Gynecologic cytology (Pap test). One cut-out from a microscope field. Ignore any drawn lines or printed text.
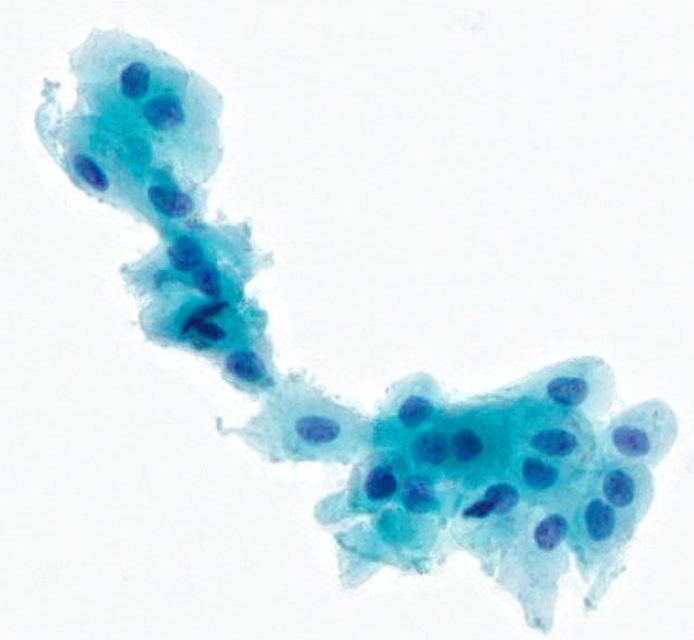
{"finding": "squamous metaplasia", "category": "non-neoplastic finding"}